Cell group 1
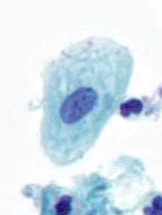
Cervical cytology, Papanicolaou stain.
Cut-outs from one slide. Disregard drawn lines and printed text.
This shows parabasal cell(s).
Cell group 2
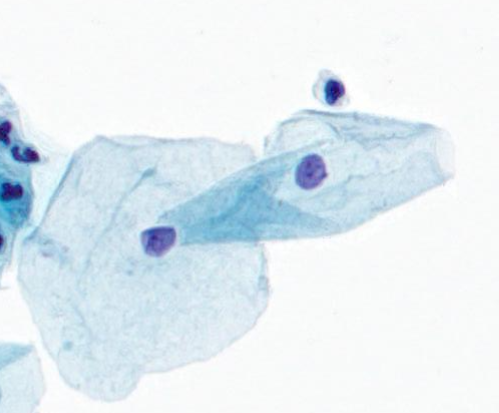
Intermediate squamous cell(s). Category: normal cellular component.